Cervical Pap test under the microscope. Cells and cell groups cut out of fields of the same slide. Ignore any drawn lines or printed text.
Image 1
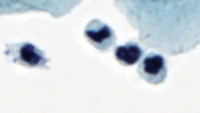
{"finding": "neutrophil(s)"}
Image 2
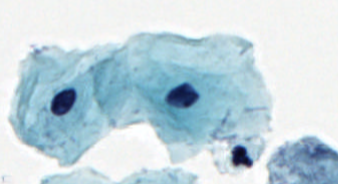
{"finding": "intermediate squamous cell(s)", "category": "normal cellular component"}
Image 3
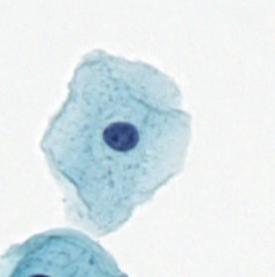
{"finding": "intermediate squamous cell(s)", "category": "normal cellular component"}